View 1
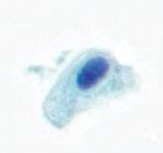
Cervical cytology, Papanicolaou stain.
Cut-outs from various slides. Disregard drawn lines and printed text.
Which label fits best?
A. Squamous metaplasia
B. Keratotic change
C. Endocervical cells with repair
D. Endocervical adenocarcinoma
A. Squamous metaplasia
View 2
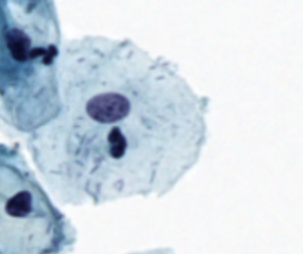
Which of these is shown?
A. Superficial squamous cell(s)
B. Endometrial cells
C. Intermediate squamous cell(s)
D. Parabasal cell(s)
C. Intermediate squamous cell(s)
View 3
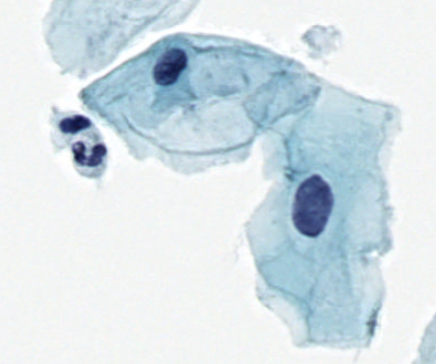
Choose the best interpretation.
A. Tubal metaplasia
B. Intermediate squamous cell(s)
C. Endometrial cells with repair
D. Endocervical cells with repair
B. Intermediate squamous cell(s)